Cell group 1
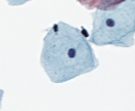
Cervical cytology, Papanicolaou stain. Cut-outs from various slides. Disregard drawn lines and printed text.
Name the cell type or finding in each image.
Read as intermediate squamous cell(s).
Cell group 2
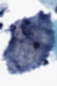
Interpretation: Gardnerella vaginalis (shift in flora suggestive of bacterial vaginosis).